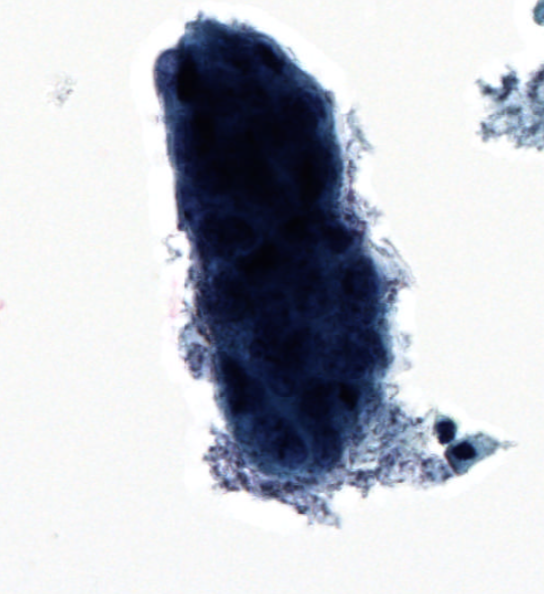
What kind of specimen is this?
Gynecologic cytology (Pap test).
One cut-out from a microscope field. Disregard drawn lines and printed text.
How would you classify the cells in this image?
Seen here: atypical glandular cells, favor neoplastic (category: epithelial cell abnormality, glandular).